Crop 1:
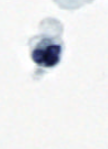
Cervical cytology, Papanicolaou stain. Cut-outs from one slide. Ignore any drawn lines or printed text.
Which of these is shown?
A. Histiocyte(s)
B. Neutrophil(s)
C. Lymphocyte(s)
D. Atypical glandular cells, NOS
B. Neutrophil(s)
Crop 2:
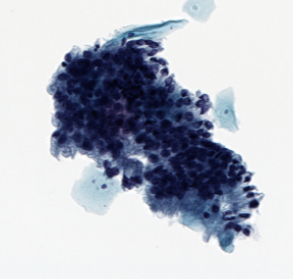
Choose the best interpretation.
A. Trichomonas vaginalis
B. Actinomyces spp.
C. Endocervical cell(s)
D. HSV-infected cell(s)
C. Endocervical cell(s)
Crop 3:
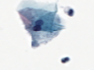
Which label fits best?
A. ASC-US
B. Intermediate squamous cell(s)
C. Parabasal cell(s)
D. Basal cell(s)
B. Intermediate squamous cell(s)